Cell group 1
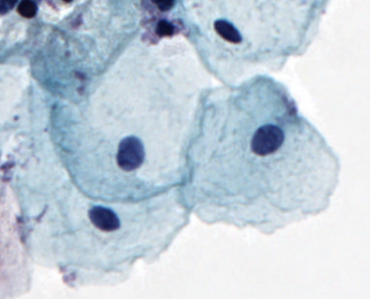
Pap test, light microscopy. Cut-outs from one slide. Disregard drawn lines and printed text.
Finding: intermediate squamous cell(s)
Category: normal cellular component
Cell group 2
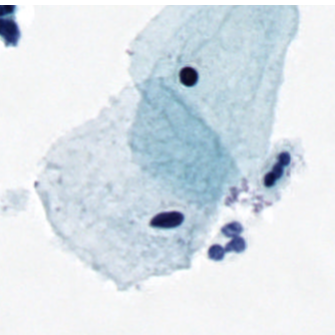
Finding: superficial squamous cell(s)
Category: normal cellular component
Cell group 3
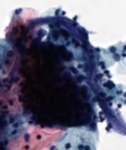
Finding: endometrial cells
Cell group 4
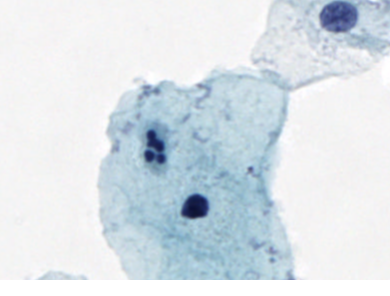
Finding: superficial squamous cell(s)
Category: normal cellular component
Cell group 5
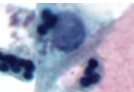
Finding: squamous metaplasia
Category: non-neoplastic finding
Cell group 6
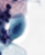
Finding: squamous metaplasia
Category: non-neoplastic finding